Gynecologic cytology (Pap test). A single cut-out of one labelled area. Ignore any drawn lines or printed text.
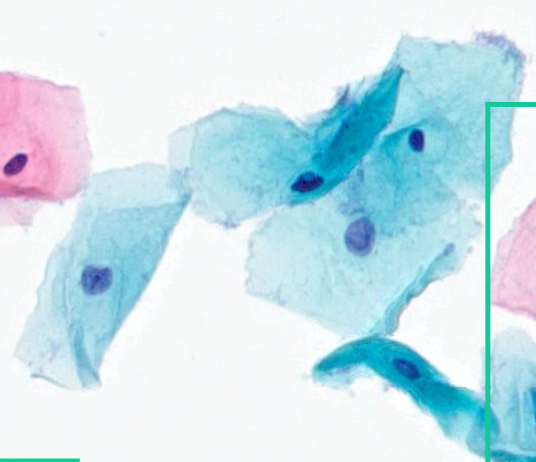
This shows intermediate squamous cell(s).